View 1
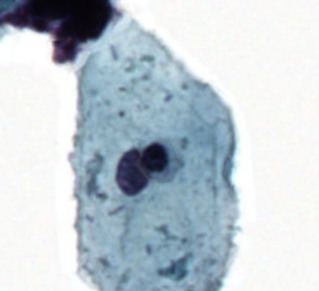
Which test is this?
Pap test, light microscopy.
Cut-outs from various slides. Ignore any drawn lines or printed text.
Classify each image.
The finding here is intermediate squamous cell(s).
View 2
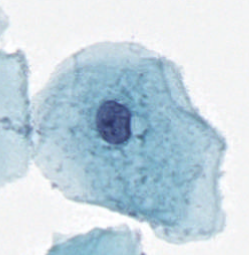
The finding here is intermediate squamous cell(s).
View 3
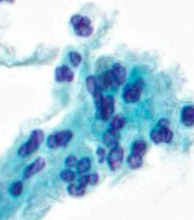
The finding here is polymorphonuclear neutrophil(s).
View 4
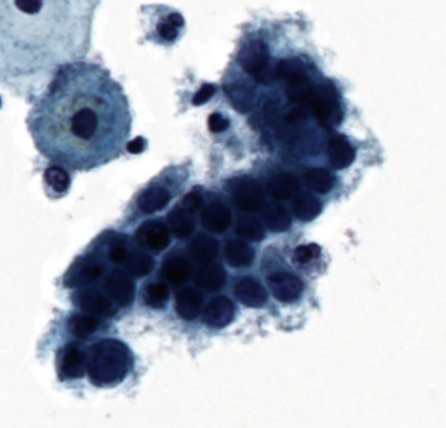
Endocervical glandular cell(s). Category: normal cellular component.
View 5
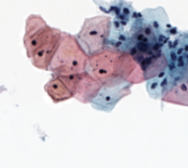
Interpretation: superficial squamous cell(s).
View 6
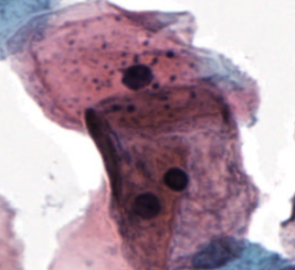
Superficial squamous cell(s).
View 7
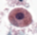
Interpretation: squamous cell(s) with repair.
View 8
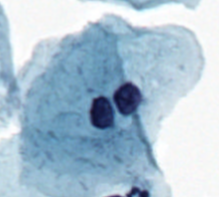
Seen here: intermediate squamous cell(s) (category: normal cellular component).